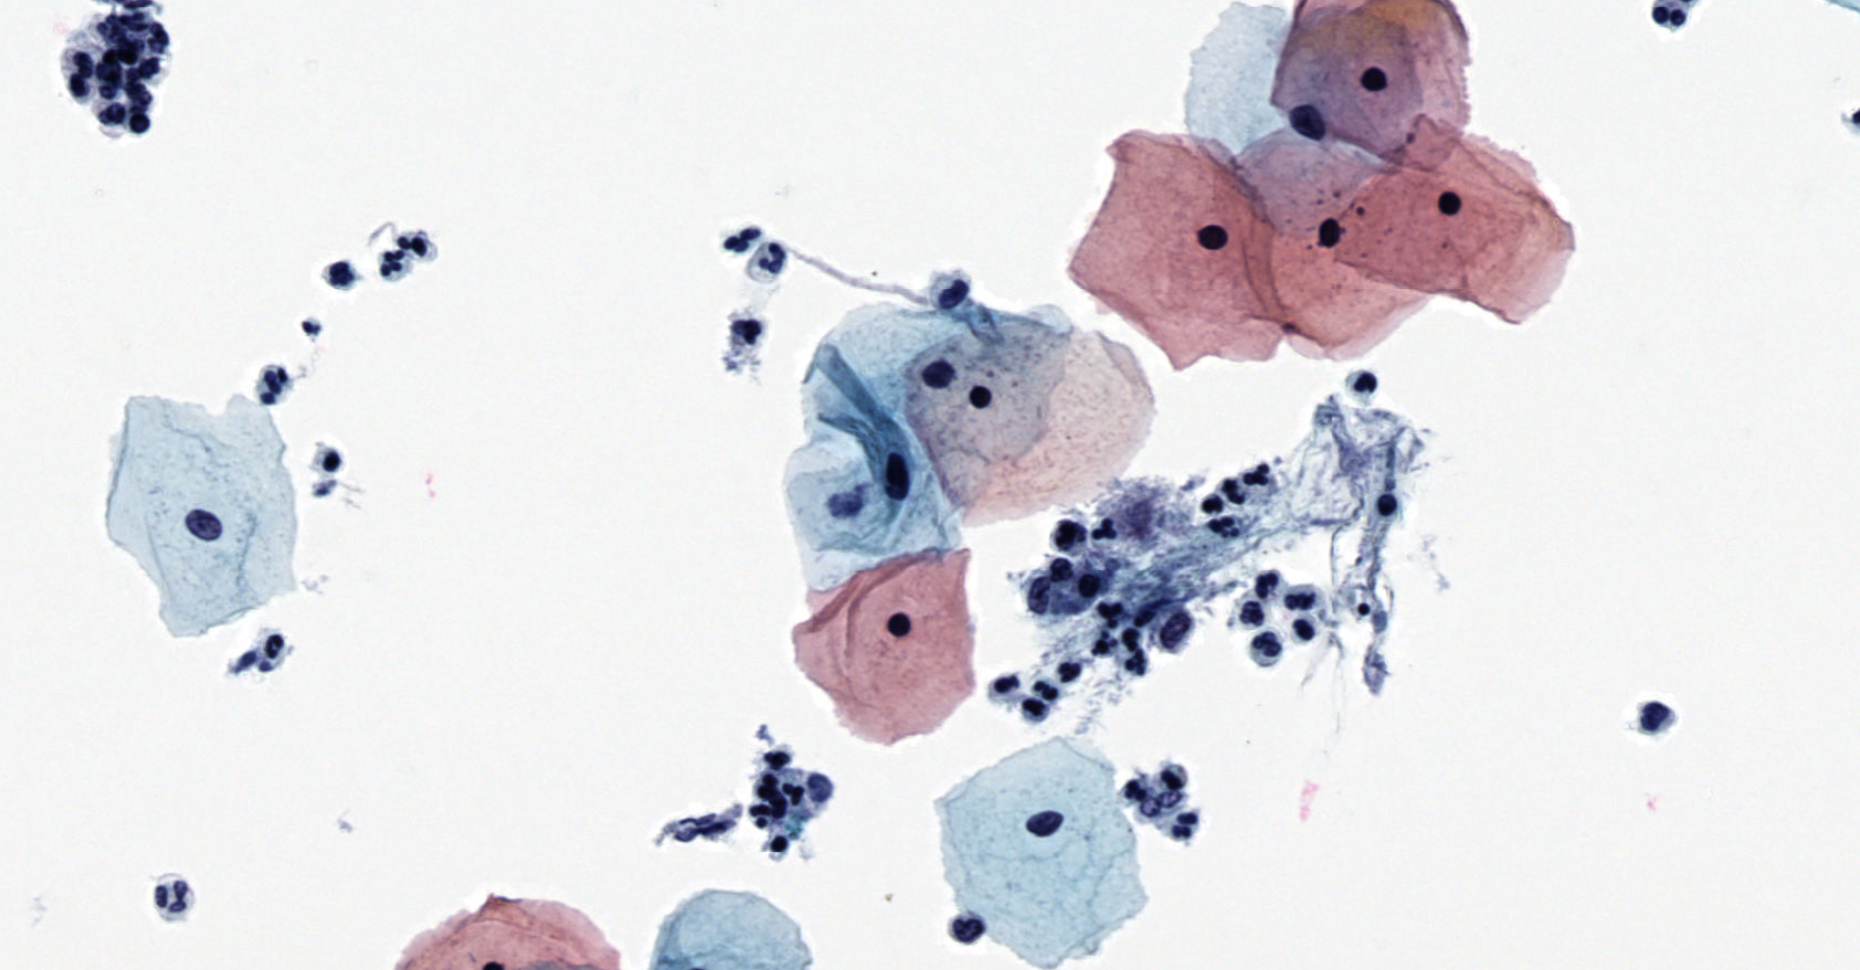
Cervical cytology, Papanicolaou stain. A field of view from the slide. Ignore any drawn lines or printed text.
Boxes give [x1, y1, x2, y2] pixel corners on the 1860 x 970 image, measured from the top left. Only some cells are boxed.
Intermediate squamous cell(s) at [44, 355, 409, 692]
Intermediate squamous cell(s) at [937, 683, 1191, 970]
Superficial squamous cell(s) at [1021, 0, 1608, 364]